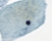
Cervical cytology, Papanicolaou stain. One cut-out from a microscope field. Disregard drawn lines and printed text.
Superficial squamous cell(s).